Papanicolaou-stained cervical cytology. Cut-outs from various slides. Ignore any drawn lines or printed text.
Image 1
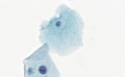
Finding: superficial squamous cell(s)
Category: normal cellular component
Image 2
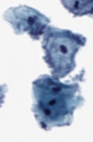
Finding: Gardnerella vaginalis
Category: organism
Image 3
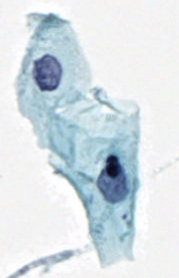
Finding: intermediate squamous cell(s)
Category: normal cellular component
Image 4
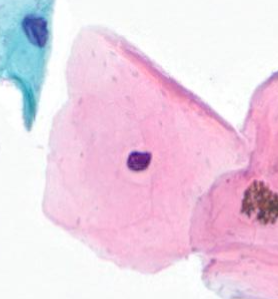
Finding: superficial squamous cell(s)
Category: normal cellular component